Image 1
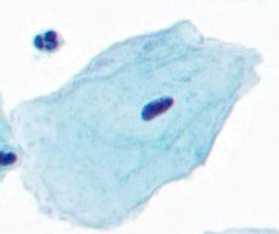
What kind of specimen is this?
Pap test, light microscopy.
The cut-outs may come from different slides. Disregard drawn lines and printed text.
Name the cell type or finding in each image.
Interpretation: superficial squamous cell(s).
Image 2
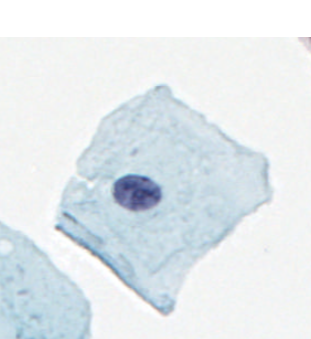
This shows intermediate squamous cell(s).
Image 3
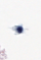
Read as polymorphonuclear neutrophil(s).
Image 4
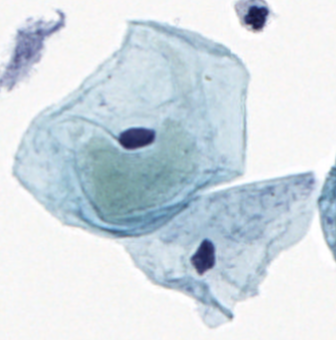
This shows intermediate squamous cell(s).
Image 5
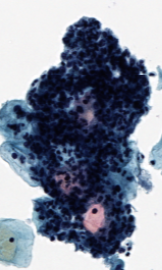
Read as polymorphonuclear neutrophil(s).
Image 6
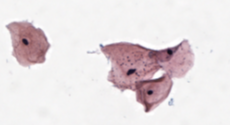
The finding here is superficial squamous cell(s).